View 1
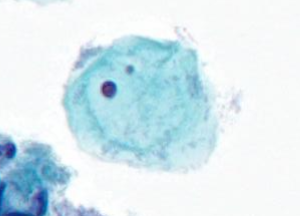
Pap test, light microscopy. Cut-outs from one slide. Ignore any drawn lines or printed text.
This shows superficial squamous cell(s).
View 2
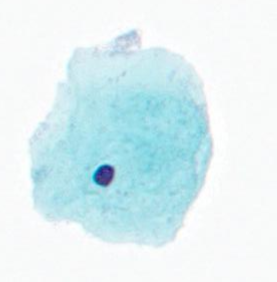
Seen here: superficial squamous cell(s) (category: normal cellular component).
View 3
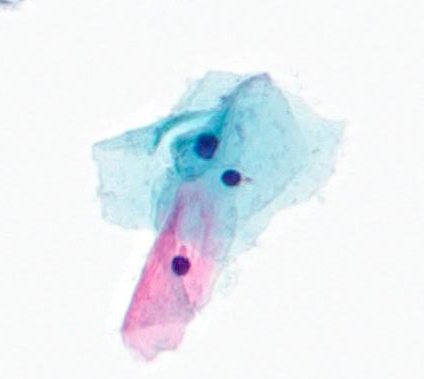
Interpretation: superficial squamous cell(s).
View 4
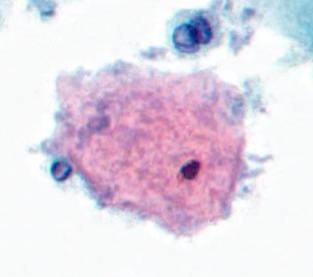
Read as Gardnerella vaginalis (shift in flora suggestive of bacterial vaginosis).